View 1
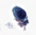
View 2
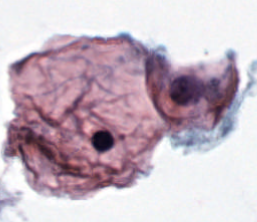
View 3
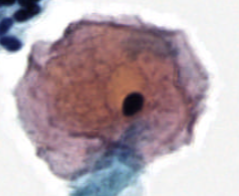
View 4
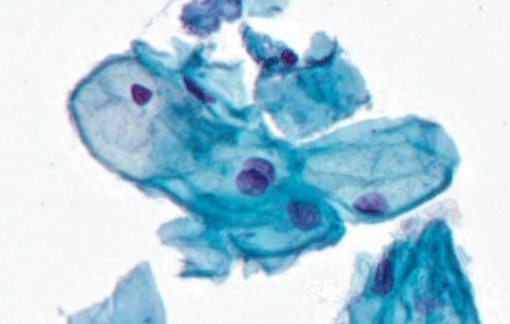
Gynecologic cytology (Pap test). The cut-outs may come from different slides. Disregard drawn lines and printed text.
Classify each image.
View 1: high-grade squamous intraepithelial lesion (HSIL)
View 2: superficial squamous cell(s)
View 3: superficial squamous cell(s)
View 4: intermediate squamous cell(s)